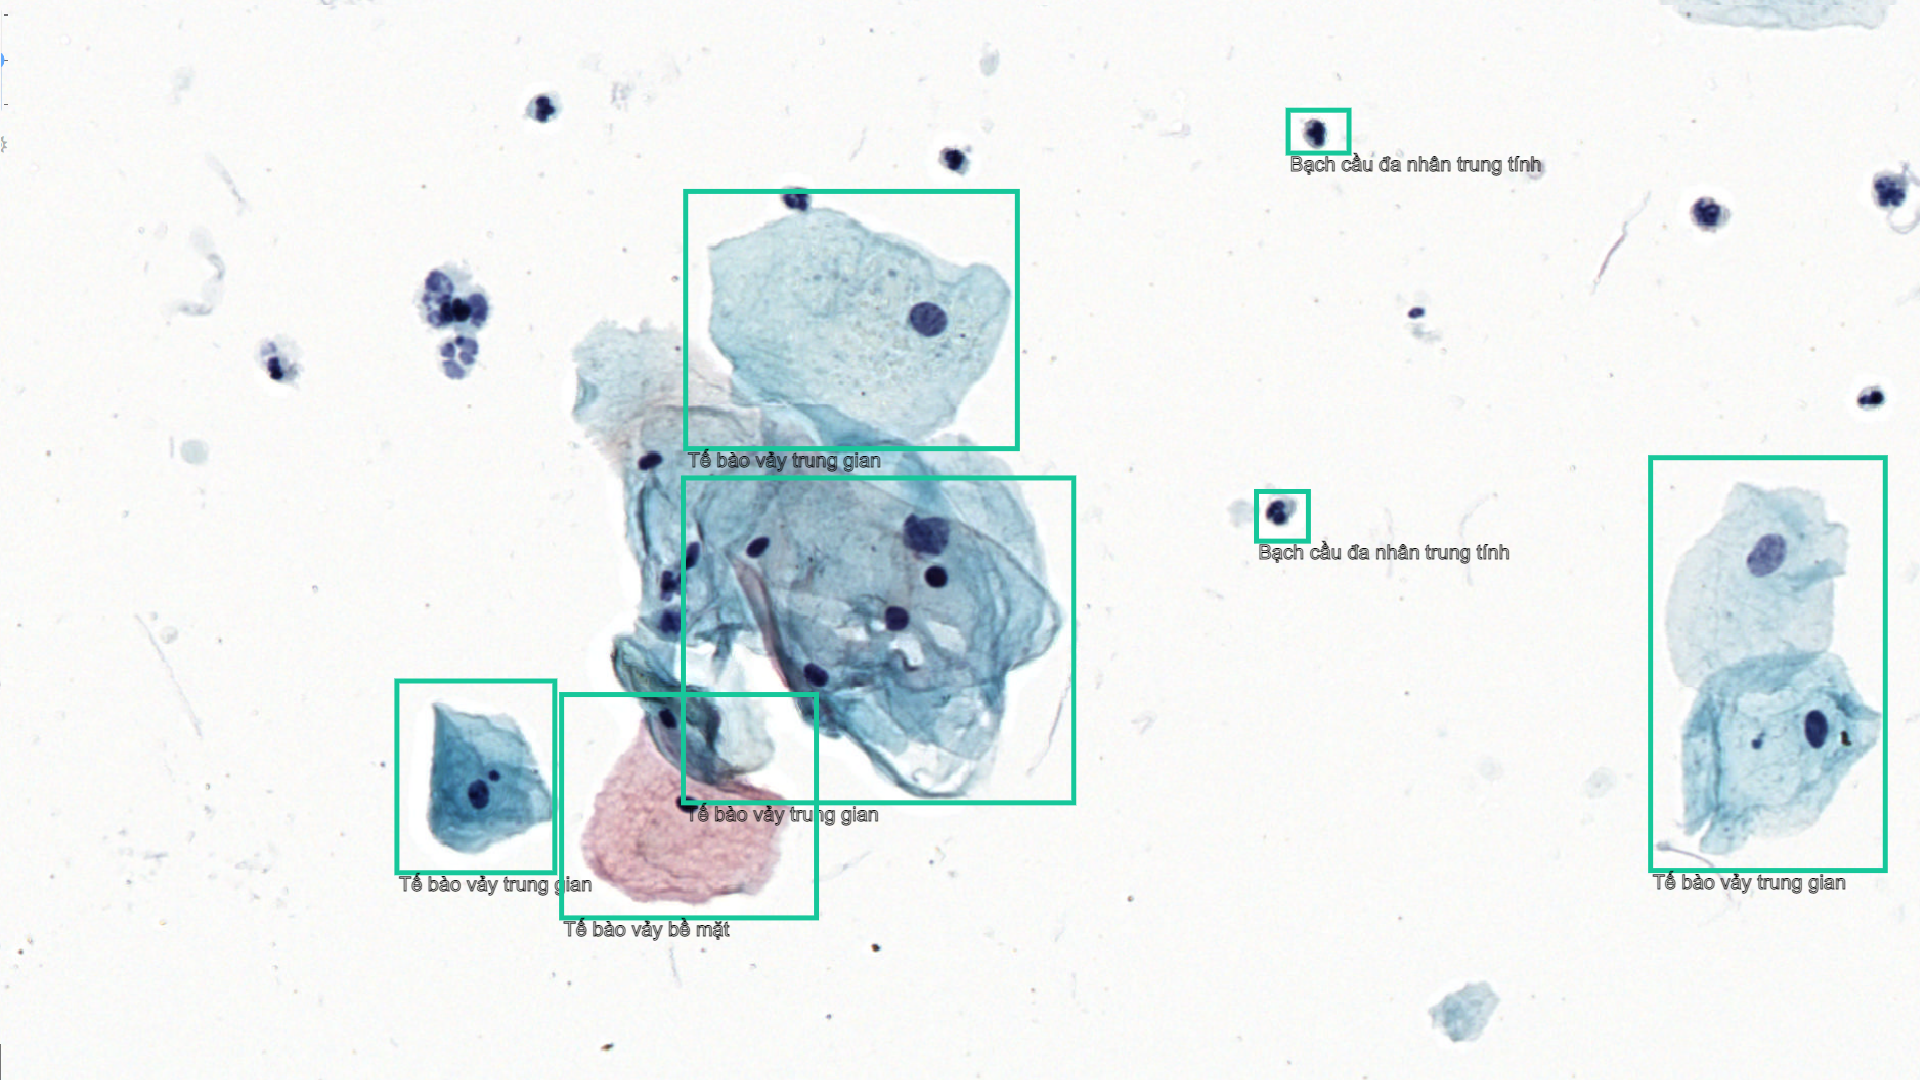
Gynecologic cytology (Pap test).
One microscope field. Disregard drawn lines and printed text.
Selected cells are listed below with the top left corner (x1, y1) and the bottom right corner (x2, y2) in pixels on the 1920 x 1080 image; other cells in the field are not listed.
1. Intermediate squamous cell(s): x1=397, y1=681, x2=555, y2=873
2. Superficial squamous cell(s): x1=562, y1=695, x2=817, y2=918
3. Intermediate squamous cell(s): x1=686, y1=191, x2=1017, y2=449
4. Intermediate squamous cell(s): x1=1651, y1=458, x2=1885, y2=871